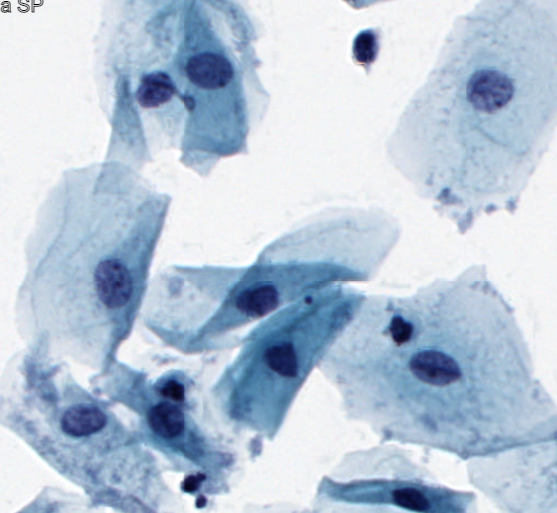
Cervical Pap test under the microscope.
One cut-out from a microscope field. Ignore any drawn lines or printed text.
Seen here: intermediate squamous cell(s) (category: normal cellular component).